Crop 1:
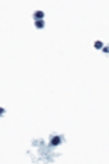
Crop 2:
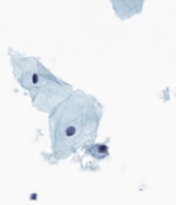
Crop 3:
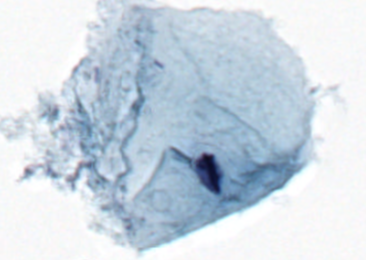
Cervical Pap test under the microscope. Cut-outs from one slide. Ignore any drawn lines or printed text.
Crop 1: neutrophil(s)
Crop 2: superficial squamous cell(s)
Crop 3: superficial squamous cell(s)